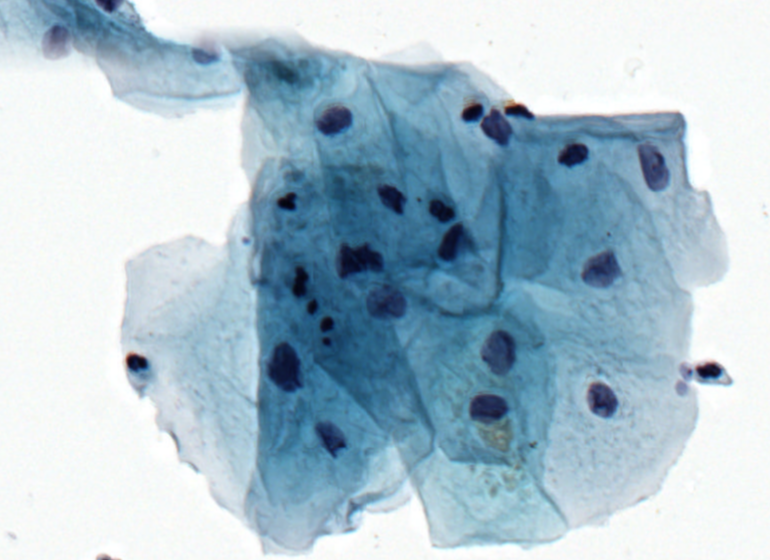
Papanicolaou-stained cervical cytology.
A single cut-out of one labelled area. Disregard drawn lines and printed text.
Intermediate squamous cell(s).